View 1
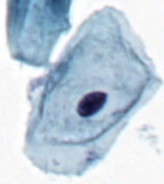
Papanicolaou-stained cervical cytology.
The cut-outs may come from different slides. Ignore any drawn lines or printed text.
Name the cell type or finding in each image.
Superficial squamous cell(s). Category: normal cellular component.
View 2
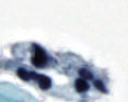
This shows polymorphonuclear neutrophil(s).
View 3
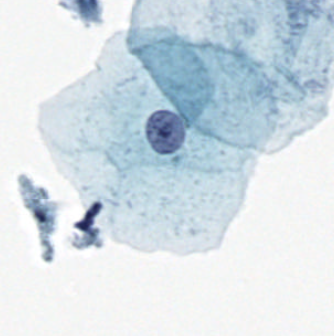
Interpretation: intermediate squamous cell(s).
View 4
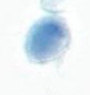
Trichomonas vaginalis. Category: organism.